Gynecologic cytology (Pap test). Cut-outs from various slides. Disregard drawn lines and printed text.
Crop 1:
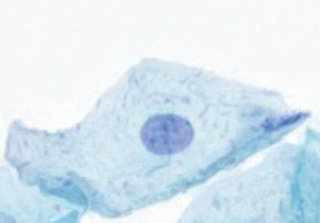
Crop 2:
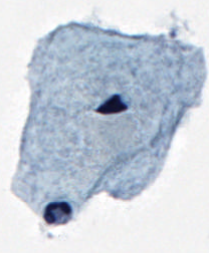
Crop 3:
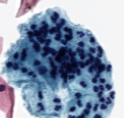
{"crop_1": "intermediate squamous cell(s)", "crop_2": "intermediate squamous cell(s)", "crop_3": "neutrophil(s)"}